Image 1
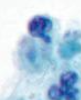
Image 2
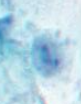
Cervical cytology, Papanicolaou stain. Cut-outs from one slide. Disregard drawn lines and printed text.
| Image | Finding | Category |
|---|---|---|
| 1 | Trichomonas vaginalis | organism |
| 2 | Trichomonas vaginalis | organism |